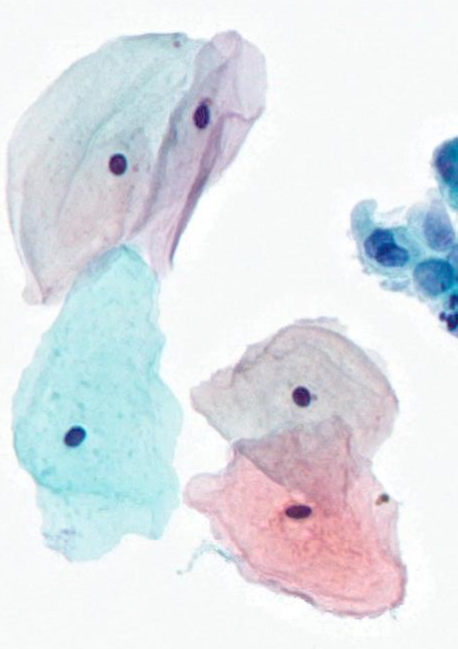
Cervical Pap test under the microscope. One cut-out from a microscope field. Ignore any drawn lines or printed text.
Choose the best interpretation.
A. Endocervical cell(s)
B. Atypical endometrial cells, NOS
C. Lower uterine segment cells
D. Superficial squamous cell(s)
D. Superficial squamous cell(s)